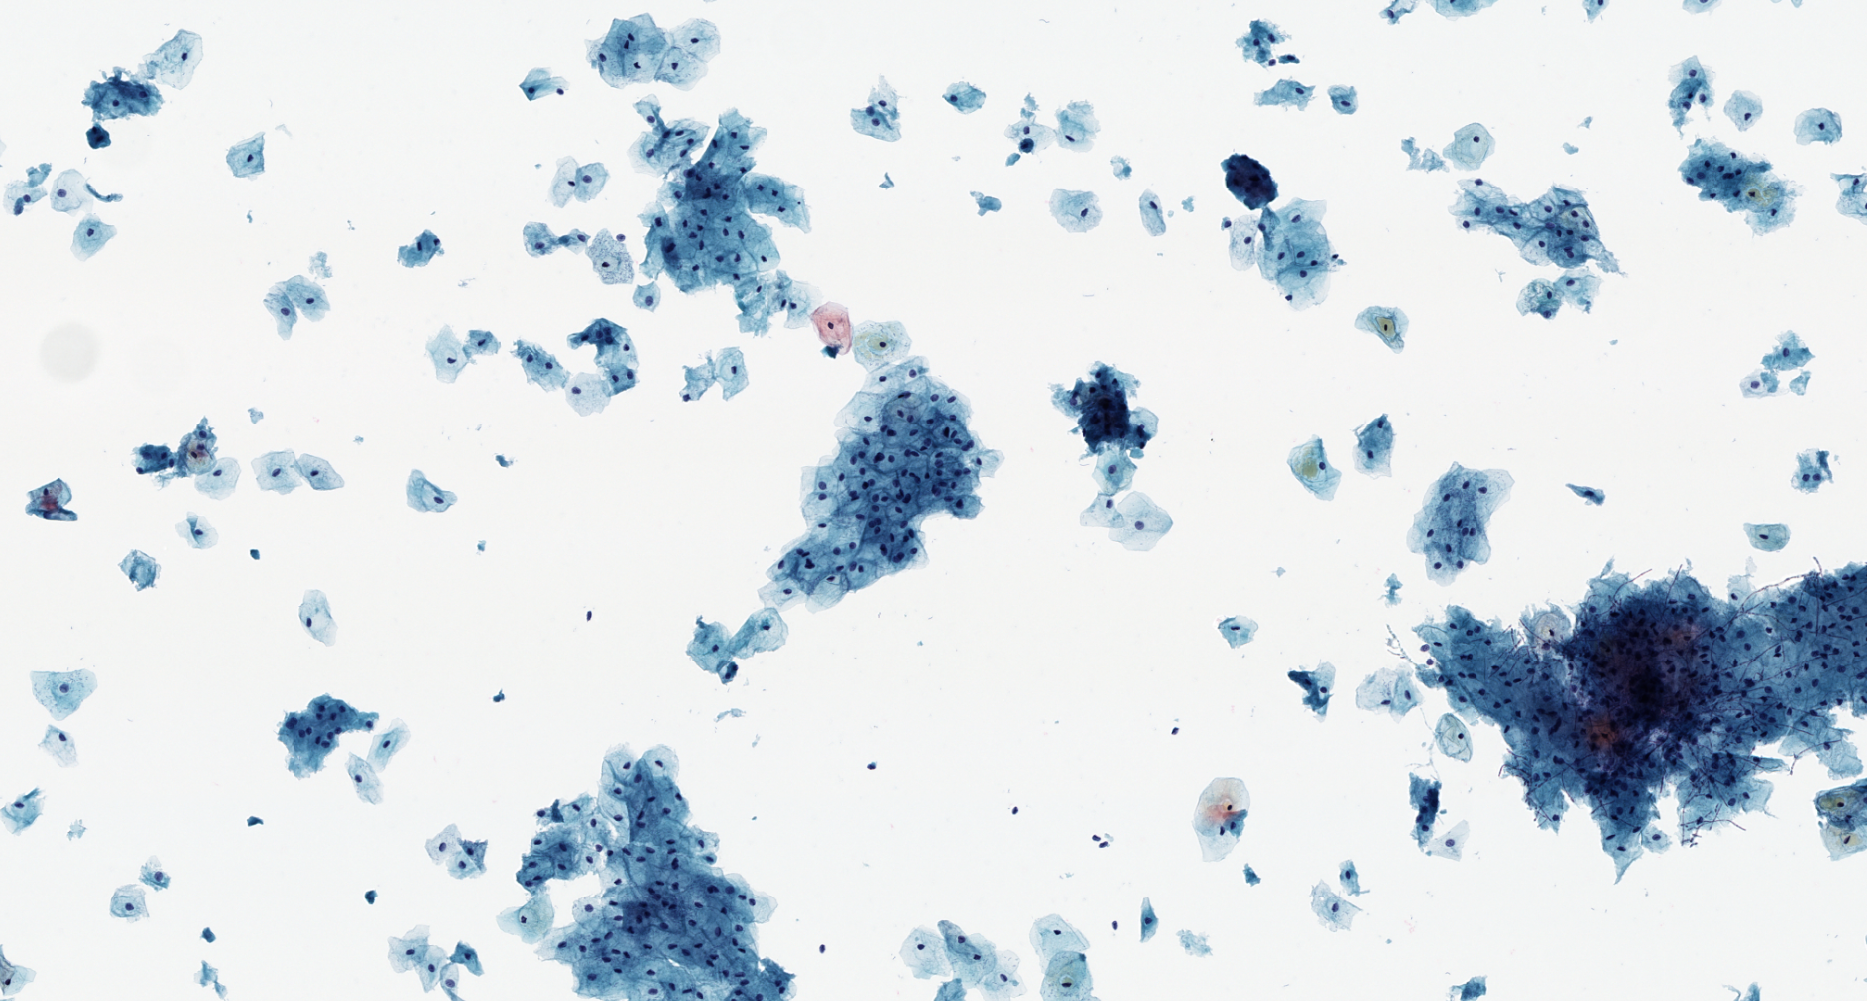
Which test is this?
Cervical Pap test under the microscope.
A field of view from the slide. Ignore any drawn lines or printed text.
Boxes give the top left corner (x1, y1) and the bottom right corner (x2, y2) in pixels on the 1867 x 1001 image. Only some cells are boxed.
1. Intermediate squamous cell(s): x1=246, y1=432, x2=359, y2=514
2. Superficial squamous cell(s): x1=797, y1=281, x2=869, y2=375
3. Fungal organisms morphologically consistent with Candida spp.: x1=1366, y1=554, x2=1864, y2=880